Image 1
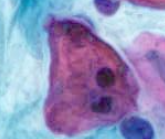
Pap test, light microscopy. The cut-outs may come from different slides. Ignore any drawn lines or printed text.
Finding: superficial squamous cell(s)
Category: normal cellular component
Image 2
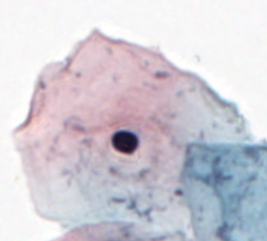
Finding: superficial squamous cell(s)
Category: normal cellular component
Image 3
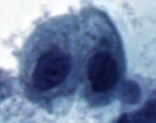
Finding: parabasal cell(s)
Category: normal cellular component
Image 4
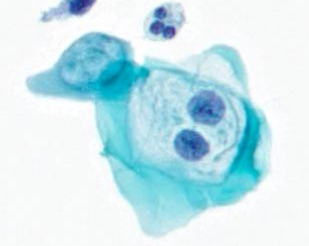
Finding: LSIL
Category: epithelial cell abnormality, squamous
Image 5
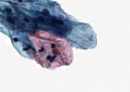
Finding: keratotic change
Category: non-neoplastic finding
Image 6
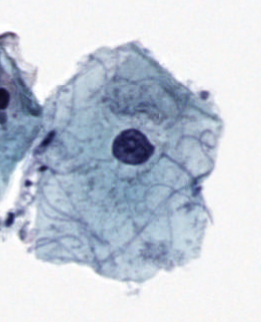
Finding: intermediate squamous cell(s)
Category: normal cellular component